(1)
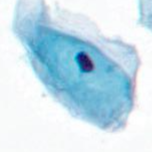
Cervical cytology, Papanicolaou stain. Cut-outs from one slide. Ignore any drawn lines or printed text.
Finding: superficial squamous cell(s)
Category: normal cellular component
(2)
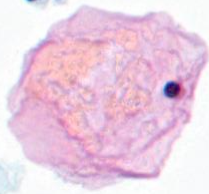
Finding: superficial squamous cell(s)
Category: normal cellular component